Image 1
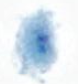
Papanicolaou-stained cervical cytology.
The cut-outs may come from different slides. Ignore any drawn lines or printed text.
Trichomonas vaginalis.
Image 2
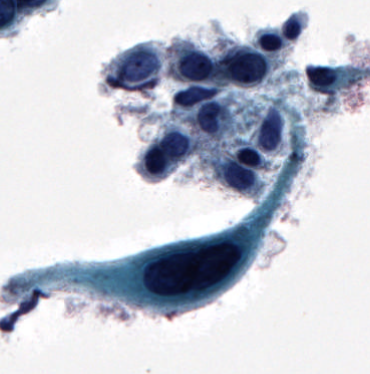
This shows squamous cell carcinoma.
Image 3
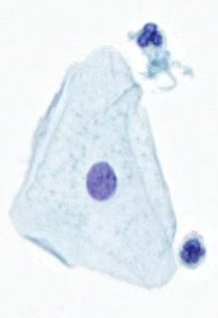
Intermediate squamous cell(s).
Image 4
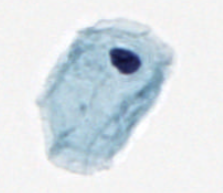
The finding here is superficial squamous cell(s).
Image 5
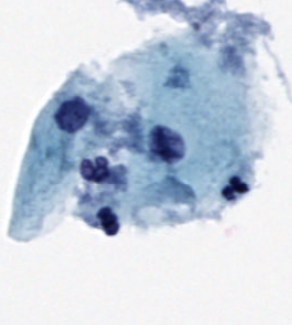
Seen here: intermediate squamous cell(s) (category: normal cellular component).
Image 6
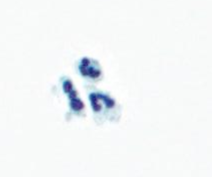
This shows neutrophil(s).